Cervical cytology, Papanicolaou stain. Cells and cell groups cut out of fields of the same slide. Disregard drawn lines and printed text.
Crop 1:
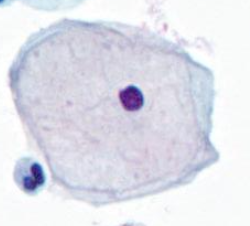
Finding: superficial squamous cell(s)
Category: normal cellular component
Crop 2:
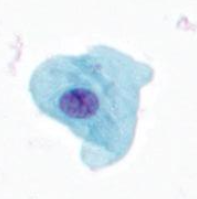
Finding: squamous metaplasia
Category: non-neoplastic finding
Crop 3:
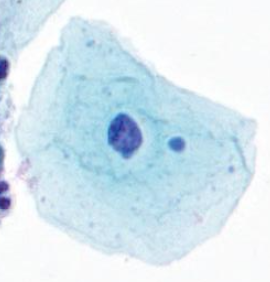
Finding: intermediate squamous cell(s)
Category: normal cellular component
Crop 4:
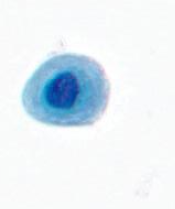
Finding: squamous metaplasia
Category: non-neoplastic finding
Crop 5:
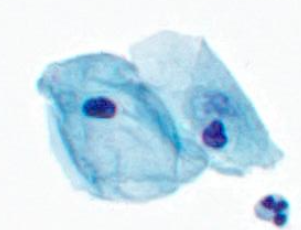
Finding: intermediate squamous cell(s)
Category: normal cellular component